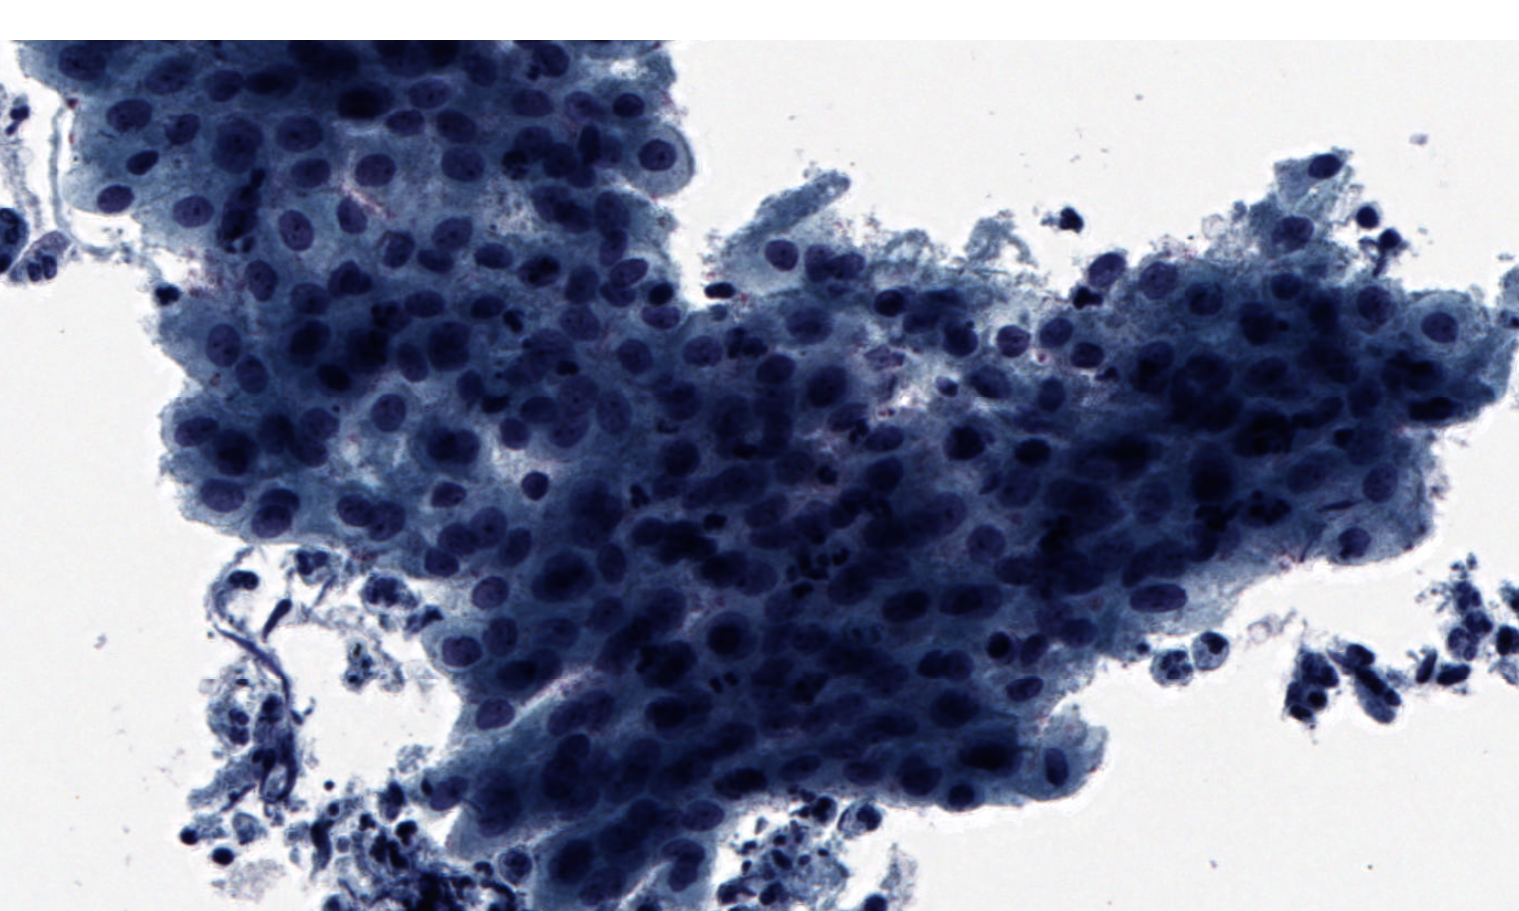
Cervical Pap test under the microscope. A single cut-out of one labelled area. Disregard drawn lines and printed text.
Finding: parabasal cell(s)
Category: normal cellular component